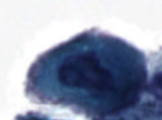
Cervical Pap test under the microscope.
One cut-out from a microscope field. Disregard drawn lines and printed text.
Squamous metaplasia. Category: non-neoplastic finding.